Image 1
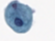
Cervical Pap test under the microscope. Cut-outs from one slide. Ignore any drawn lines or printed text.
Read as intermediate squamous cell(s).
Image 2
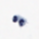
Read as polymorphonuclear neutrophil(s).
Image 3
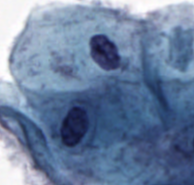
Intermediate squamous cell(s). Category: normal cellular component.
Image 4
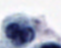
Read as polymorphonuclear neutrophil(s).